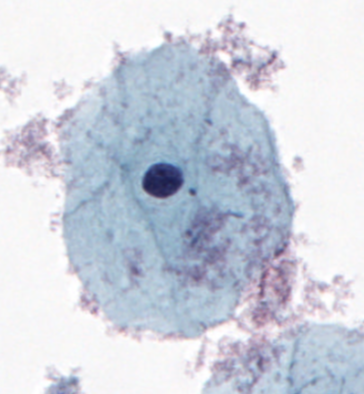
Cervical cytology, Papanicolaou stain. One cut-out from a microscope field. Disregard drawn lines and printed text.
Finding: intermediate squamous cell(s)
Category: normal cellular component